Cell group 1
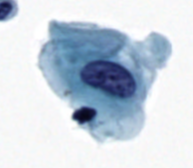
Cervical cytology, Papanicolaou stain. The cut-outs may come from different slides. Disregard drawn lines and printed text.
Finding: low-grade squamous intraepithelial lesion (LSIL)
Category: epithelial cell abnormality, squamous
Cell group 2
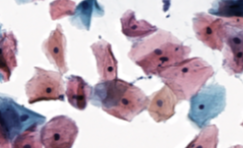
Finding: Candida spp.
Category: organism